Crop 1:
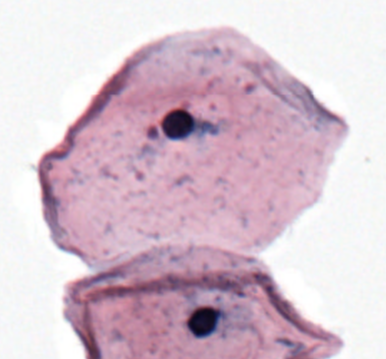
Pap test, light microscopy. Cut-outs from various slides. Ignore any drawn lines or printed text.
Finding: superficial squamous cell(s)
Category: normal cellular component
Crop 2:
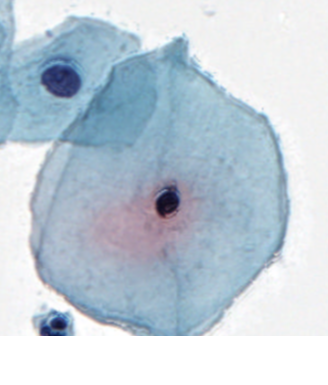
Finding: superficial squamous cell(s)
Category: normal cellular component
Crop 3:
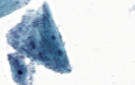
Finding: Gardnerella vaginalis
Category: organism